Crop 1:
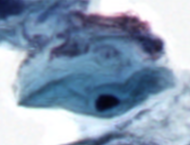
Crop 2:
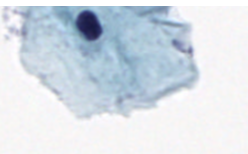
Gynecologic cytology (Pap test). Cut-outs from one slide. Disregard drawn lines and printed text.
Crop 1: intermediate squamous cell(s)
Crop 2: intermediate squamous cell(s)